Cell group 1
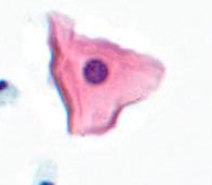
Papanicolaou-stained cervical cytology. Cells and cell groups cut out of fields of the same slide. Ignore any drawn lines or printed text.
Interpretation: ASC-US.
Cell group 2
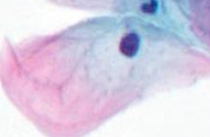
The finding here is superficial squamous cell(s).
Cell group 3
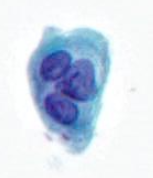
Interpretation: ASC-H.
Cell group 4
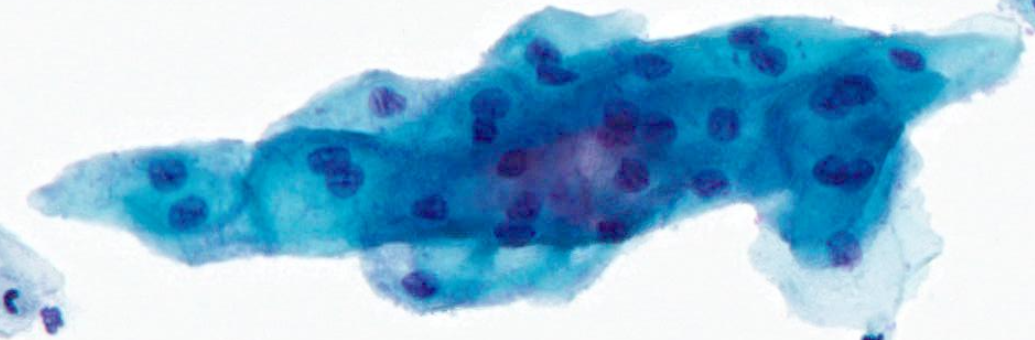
Read as squamous metaplasia.
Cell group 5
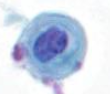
Interpretation: squamous metaplasia.